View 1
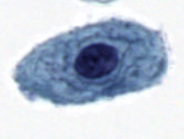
Pap test, light microscopy.
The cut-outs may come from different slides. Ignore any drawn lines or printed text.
Parabasal cell(s). Category: normal cellular component.
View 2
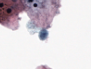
Interpretation: Trichomonas vaginalis.
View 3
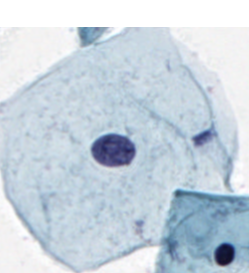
The finding here is intermediate squamous cell(s).
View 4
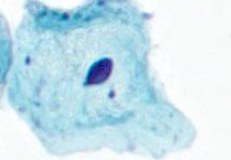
Superficial squamous cell(s).
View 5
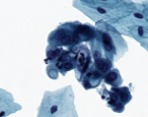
Seen here: atypical squamous cells, cannot exclude HSIL (ASC-H) (category: epithelial cell abnormality, squamous).
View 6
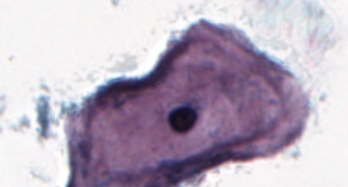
The finding here is superficial squamous cell(s).